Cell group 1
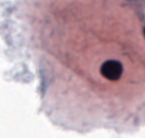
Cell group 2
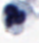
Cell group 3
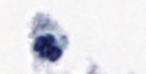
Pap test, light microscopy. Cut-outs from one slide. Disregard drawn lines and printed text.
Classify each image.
Cell group 1: superficial squamous cell(s)
Cell group 2: neutrophil(s)
Cell group 3: neutrophil(s)